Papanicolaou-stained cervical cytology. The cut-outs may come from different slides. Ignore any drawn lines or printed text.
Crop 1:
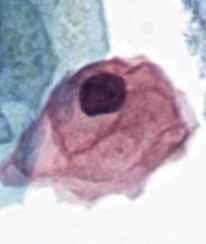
{"finding": "ASC-US", "category": "epithelial cell abnormality, squamous"}
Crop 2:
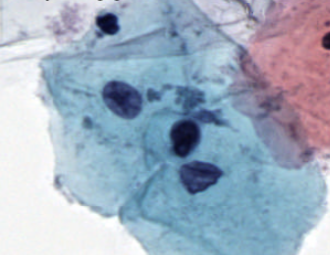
{"finding": "intermediate squamous cell(s)", "category": "normal cellular component"}
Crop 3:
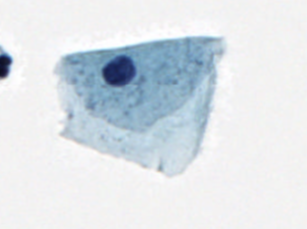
{"finding": "intermediate squamous cell(s)", "category": "normal cellular component"}
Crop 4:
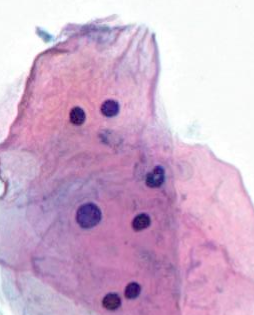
{"finding": "superficial squamous cell(s)", "category": "normal cellular component"}
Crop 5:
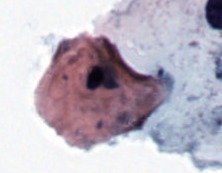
{"finding": "superficial squamous cell(s)", "category": "normal cellular component"}
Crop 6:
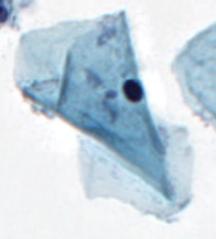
{"finding": "superficial squamous cell(s)", "category": "normal cellular component"}
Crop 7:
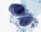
{"finding": "HSIL", "category": "epithelial cell abnormality, squamous"}
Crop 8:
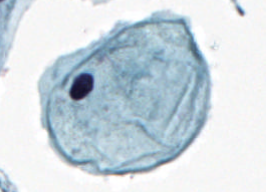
{"finding": "superficial squamous cell(s)", "category": "normal cellular component"}